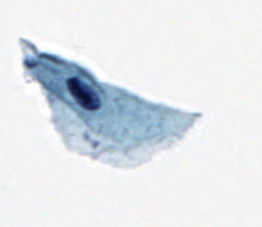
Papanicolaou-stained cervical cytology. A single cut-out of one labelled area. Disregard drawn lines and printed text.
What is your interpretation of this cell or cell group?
This shows intermediate squamous cell(s).